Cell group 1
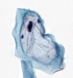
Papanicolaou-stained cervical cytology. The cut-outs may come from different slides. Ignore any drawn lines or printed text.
LSIL. Category: epithelial cell abnormality, squamous.
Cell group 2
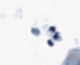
Trichomonas vaginalis.
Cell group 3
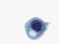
Atypical squamous cells, cannot exclude HSIL (ASC-H). Category: epithelial cell abnormality, squamous.
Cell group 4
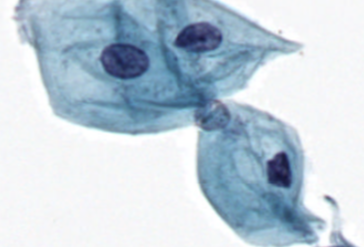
Interpretation: intermediate squamous cell(s).
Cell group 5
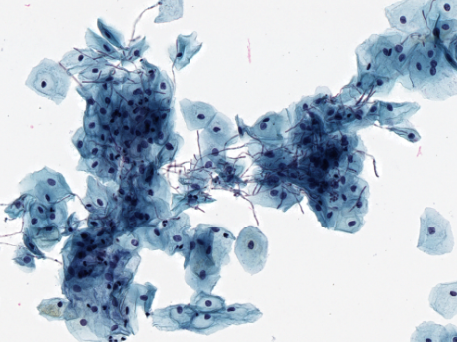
Fungal organisms morphologically consistent with Candida spp.